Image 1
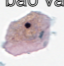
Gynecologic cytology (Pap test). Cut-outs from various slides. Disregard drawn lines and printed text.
The finding here is superficial squamous cell(s).
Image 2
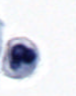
This shows neutrophil(s).
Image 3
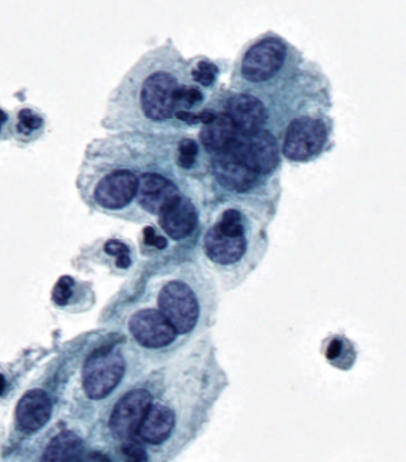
Atypical squamous cells, cannot exclude HSIL (ASC-H).